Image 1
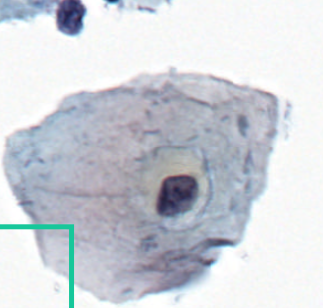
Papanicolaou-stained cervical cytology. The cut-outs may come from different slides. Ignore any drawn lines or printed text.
Finding: intermediate squamous cell(s)
Category: normal cellular component
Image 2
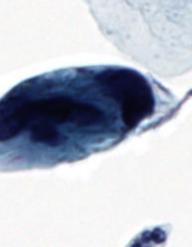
Finding: ASC-H
Category: epithelial cell abnormality, squamous